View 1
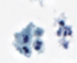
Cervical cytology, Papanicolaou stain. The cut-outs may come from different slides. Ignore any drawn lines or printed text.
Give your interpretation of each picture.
Trichomonas vaginalis. Category: organism.
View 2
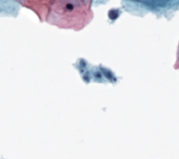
This shows Trichomonas vaginalis.
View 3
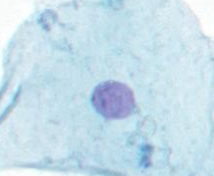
Intermediate squamous cell(s). Category: normal cellular component.
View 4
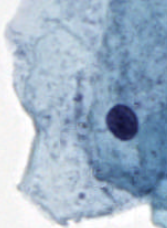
Read as intermediate squamous cell(s).
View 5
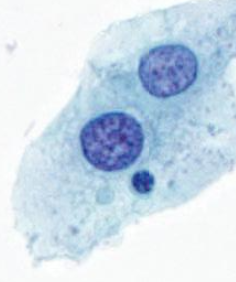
Read as LSIL.
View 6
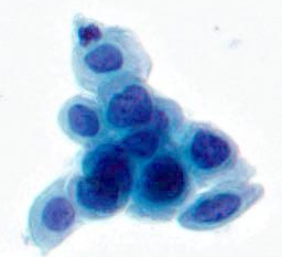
ASC-H. Category: epithelial cell abnormality, squamous.